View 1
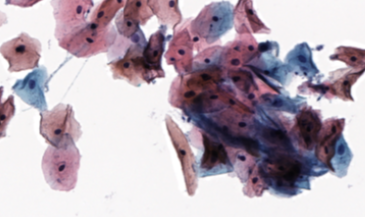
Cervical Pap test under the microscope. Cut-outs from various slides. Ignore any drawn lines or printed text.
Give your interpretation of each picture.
Fungal organisms morphologically consistent with Candida spp.
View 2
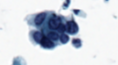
Read as high-grade squamous intraepithelial lesion (HSIL).
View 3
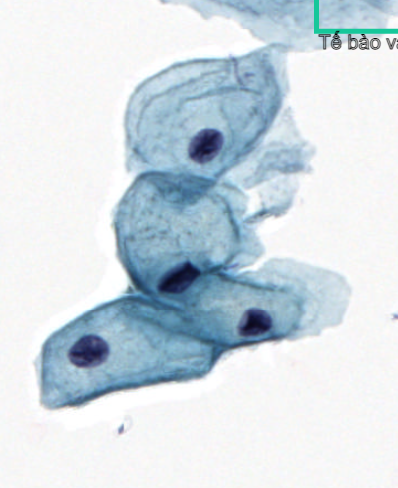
This shows intermediate squamous cell(s).
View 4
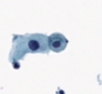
The finding here is squamous metaplasia.